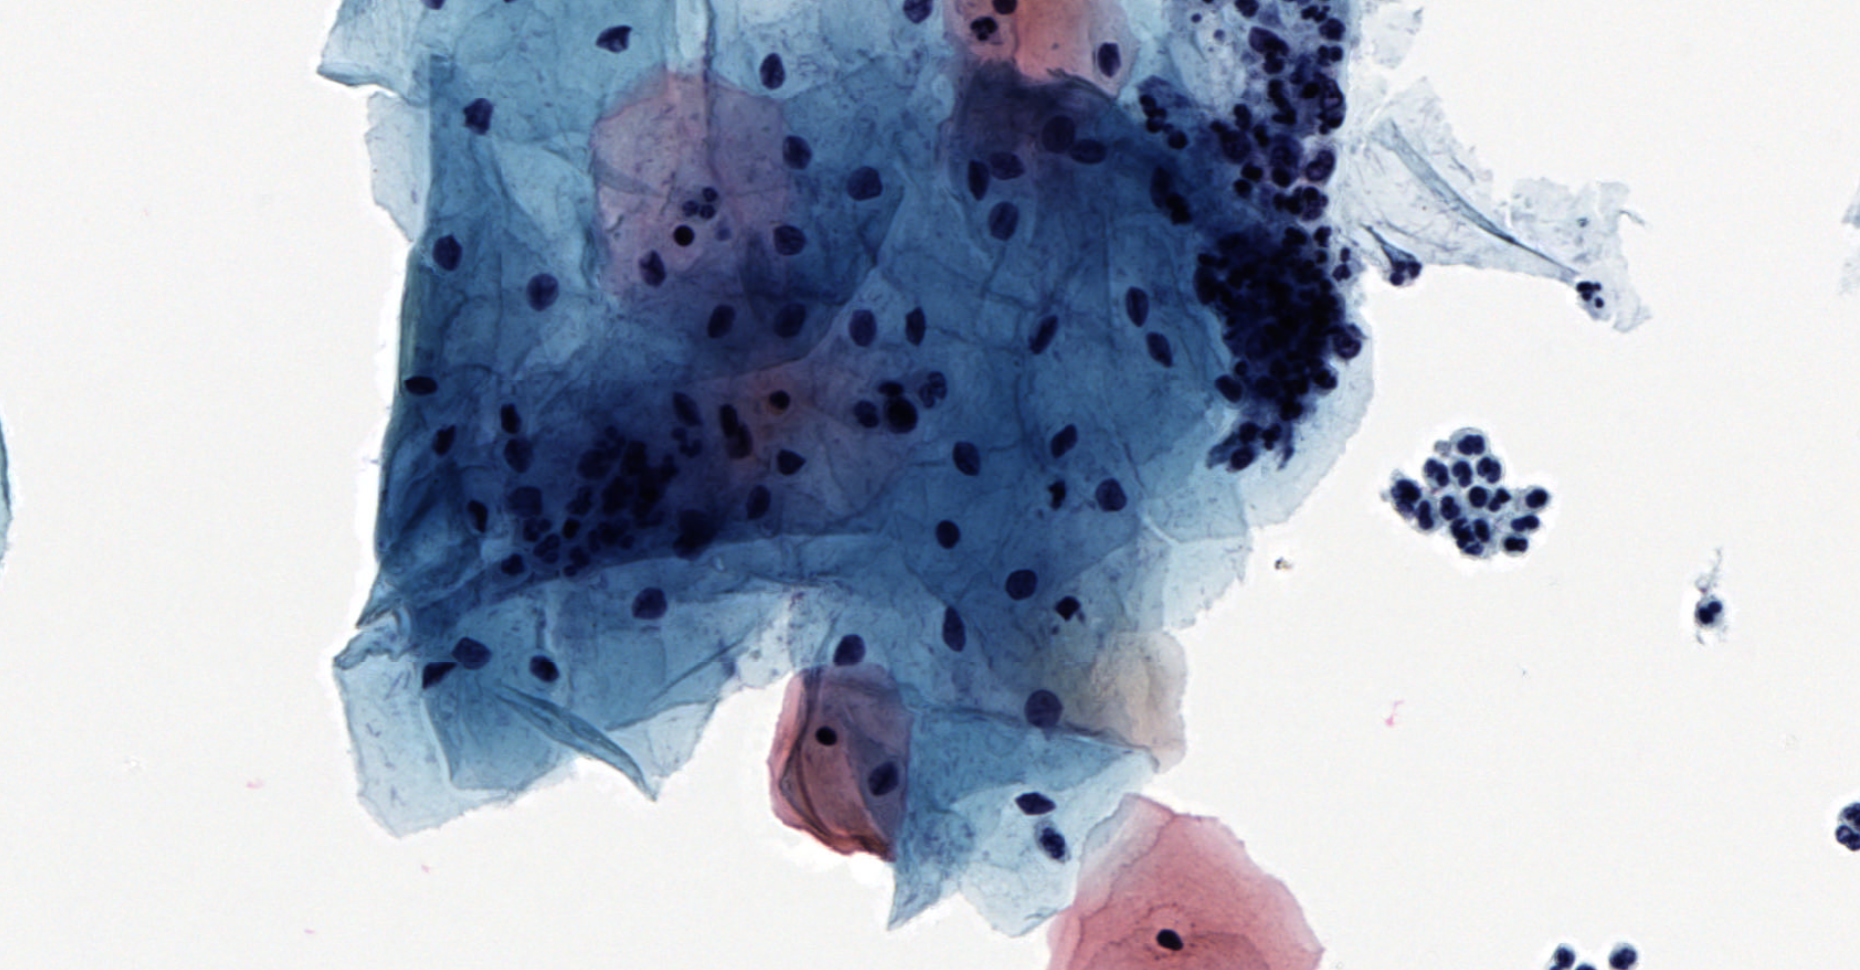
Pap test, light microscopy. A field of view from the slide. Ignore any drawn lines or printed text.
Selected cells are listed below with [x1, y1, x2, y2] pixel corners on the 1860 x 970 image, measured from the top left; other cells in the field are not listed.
- [288, 593, 607, 827]: intermediate squamous cell(s)
- [583, 156, 1149, 595]: intermediate squamous cell(s)